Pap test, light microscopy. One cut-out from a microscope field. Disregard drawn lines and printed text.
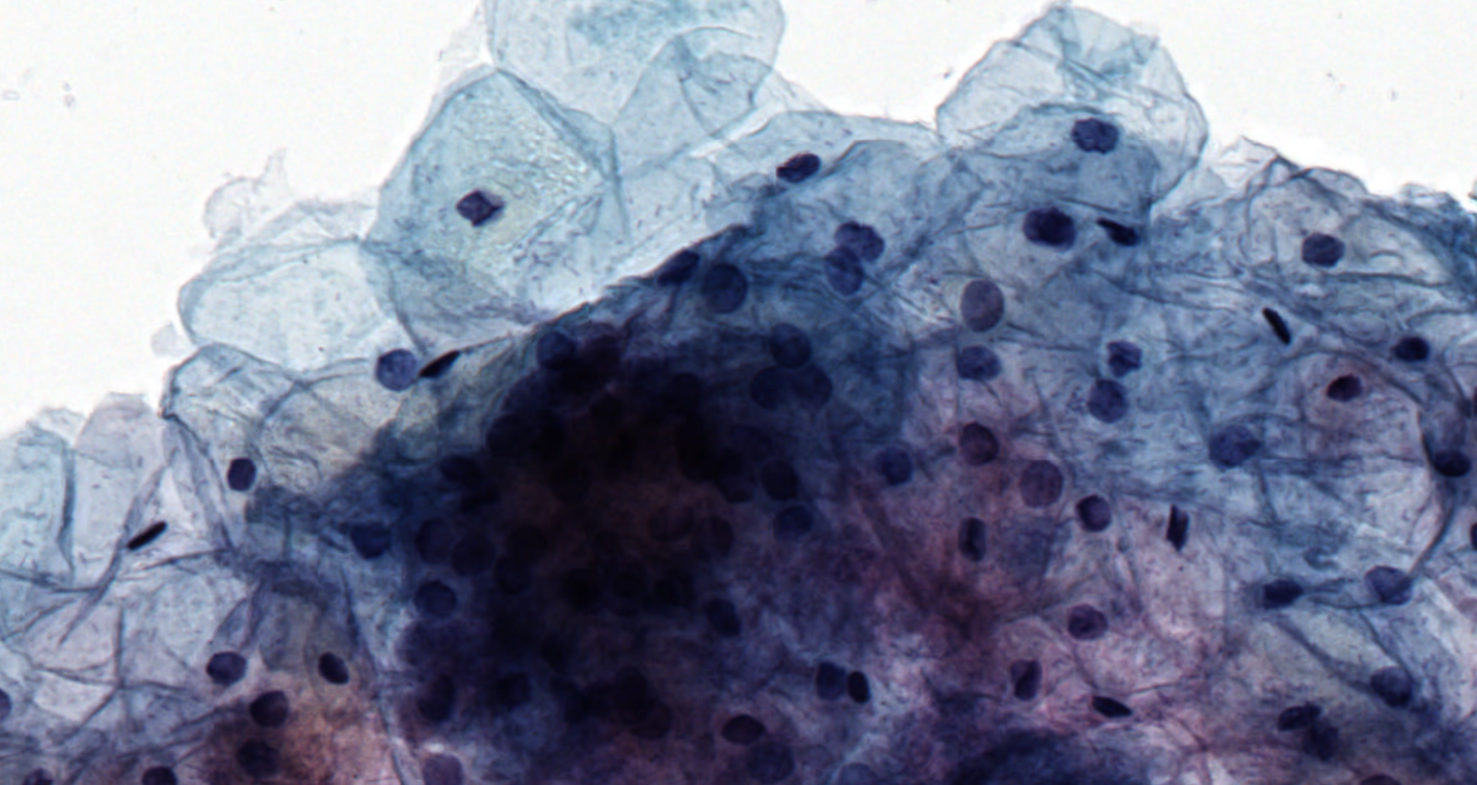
Gardnerella vaginalis (shift in flora suggestive of bacterial vaginosis). Category: organism.